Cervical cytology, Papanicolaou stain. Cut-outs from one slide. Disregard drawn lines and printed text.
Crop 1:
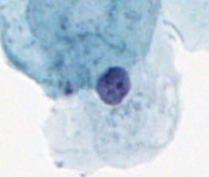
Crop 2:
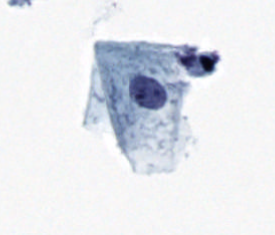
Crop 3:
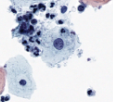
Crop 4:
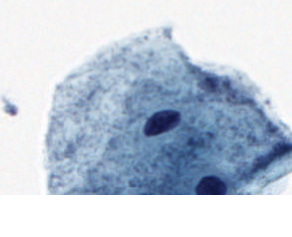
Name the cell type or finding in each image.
Crop 1: intermediate squamous cell(s)
Crop 2: intermediate squamous cell(s)
Crop 3: intermediate squamous cell(s)
Crop 4: superficial squamous cell(s)